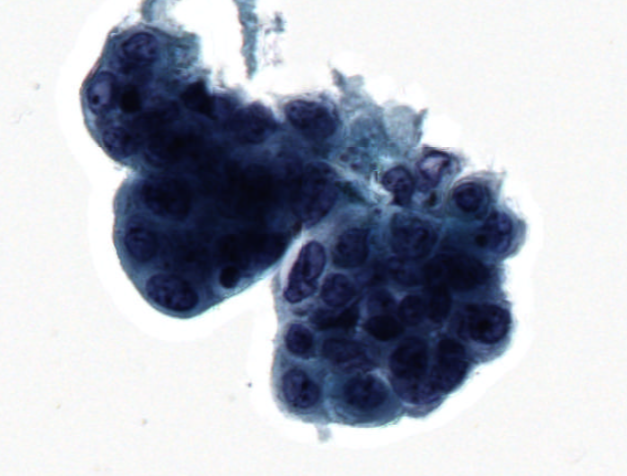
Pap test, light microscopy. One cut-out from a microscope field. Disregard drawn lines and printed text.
Atypical glandular cells, favor neoplastic. Category: epithelial cell abnormality, glandular.